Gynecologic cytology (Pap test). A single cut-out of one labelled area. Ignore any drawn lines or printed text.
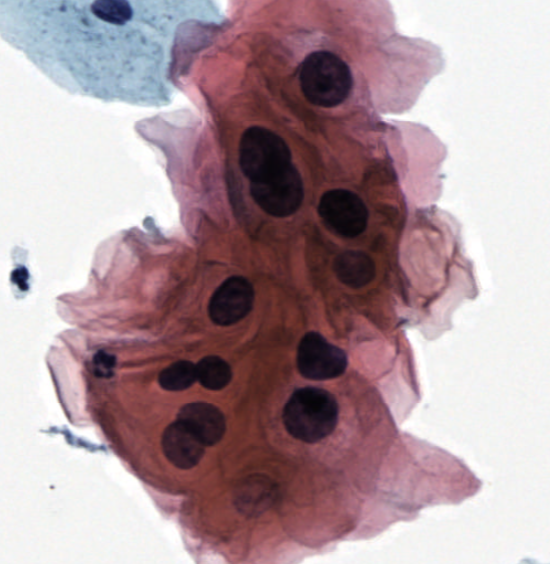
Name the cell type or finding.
The finding here is low-grade squamous intraepithelial lesion (LSIL).